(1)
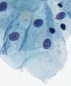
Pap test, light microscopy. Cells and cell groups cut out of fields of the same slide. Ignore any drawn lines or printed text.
The finding here is squamous cell(s) with repair.
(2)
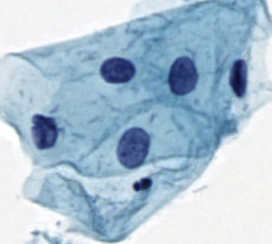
Squamous cell(s) with repair.
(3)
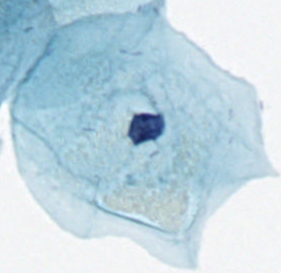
This shows intermediate squamous cell(s).
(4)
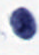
Lymphocyte(s).
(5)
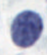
Interpretation: lymphocyte(s).
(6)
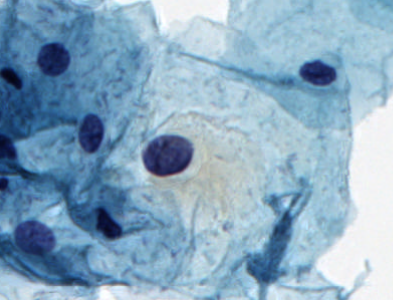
The finding here is intermediate squamous cell(s).
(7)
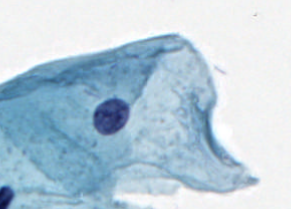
This shows intermediate squamous cell(s).
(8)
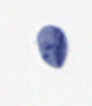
The finding here is lymphocyte(s).